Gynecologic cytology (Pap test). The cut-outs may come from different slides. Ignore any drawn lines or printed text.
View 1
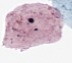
Interpretation: superficial squamous cell(s).
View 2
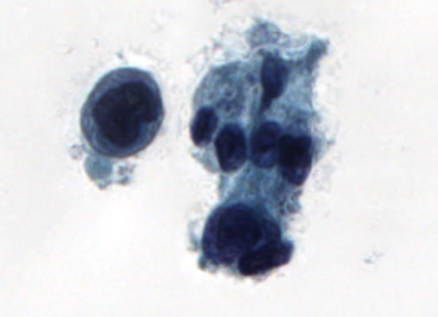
Atypical endocervical cells, favor neoplastic.
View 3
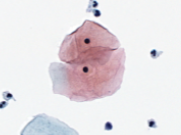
Seen here: superficial squamous cell(s) (category: normal cellular component).
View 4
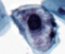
The finding here is LSIL.
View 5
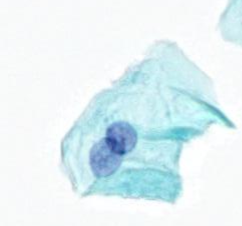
Read as intermediate squamous cell(s).